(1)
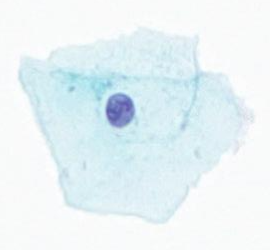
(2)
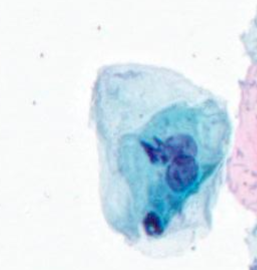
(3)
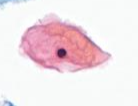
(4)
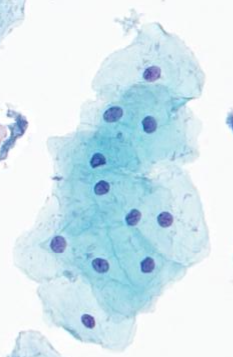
Papanicolaou-stained cervical cytology.
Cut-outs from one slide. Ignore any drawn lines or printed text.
Image 1: intermediate squamous cell(s)
Image 2: intermediate squamous cell(s)
Image 3: superficial squamous cell(s)
Image 4: intermediate squamous cell(s)